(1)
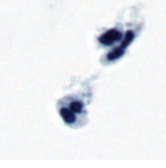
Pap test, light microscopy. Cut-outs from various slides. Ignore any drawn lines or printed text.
{"finding": "neutrophil(s)"}
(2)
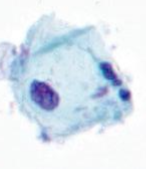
{"finding": "intermediate squamous cell(s)", "category": "normal cellular component"}